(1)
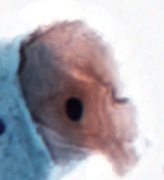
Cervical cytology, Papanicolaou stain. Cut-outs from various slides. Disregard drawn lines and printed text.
Finding: superficial squamous cell(s)
Category: normal cellular component
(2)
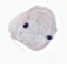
Finding: superficial squamous cell(s)
Category: normal cellular component
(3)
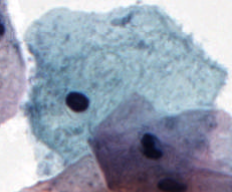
Finding: superficial squamous cell(s)
Category: normal cellular component
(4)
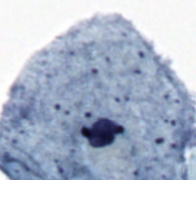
Finding: intermediate squamous cell(s)
Category: normal cellular component
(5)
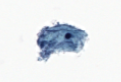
Finding: Gardnerella vaginalis
Category: organism